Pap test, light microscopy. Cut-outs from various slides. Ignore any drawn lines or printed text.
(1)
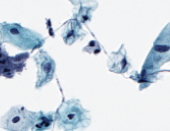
Finding: fungal organisms morphologically consistent with Candida spp.
Category: organism
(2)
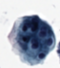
Finding: endocervical cell(s)
Category: normal cellular component
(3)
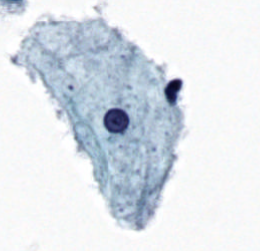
Finding: superficial squamous cell(s)
Category: normal cellular component
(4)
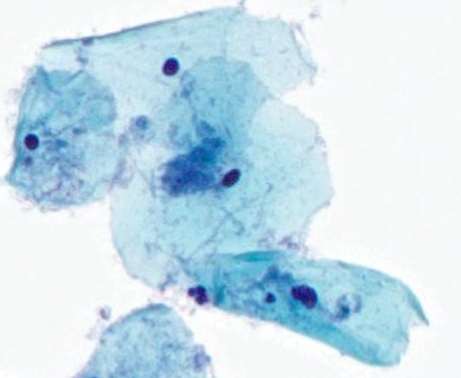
Finding: superficial squamous cell(s)
Category: normal cellular component
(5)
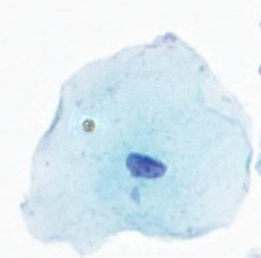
Finding: intermediate squamous cell(s)
Category: normal cellular component